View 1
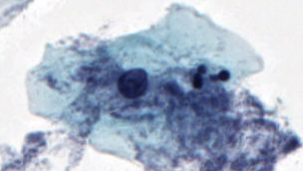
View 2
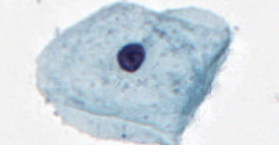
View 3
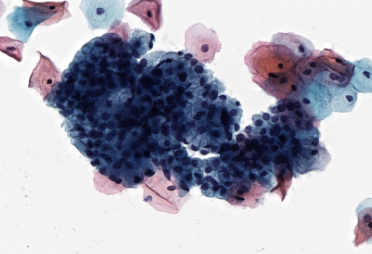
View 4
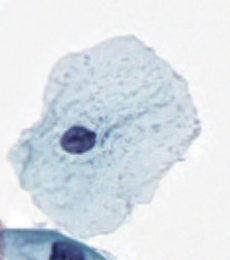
Pap test, light microscopy.
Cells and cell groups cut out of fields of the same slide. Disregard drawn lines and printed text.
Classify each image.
View 1: intermediate squamous cell(s)
View 2: intermediate squamous cell(s)
View 3: endocervical glandular cell(s)
View 4: intermediate squamous cell(s)